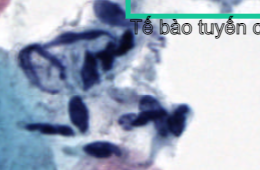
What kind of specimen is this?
Pap test, light microscopy.
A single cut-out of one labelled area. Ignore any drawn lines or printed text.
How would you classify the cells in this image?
This shows endocervical glandular cell(s).